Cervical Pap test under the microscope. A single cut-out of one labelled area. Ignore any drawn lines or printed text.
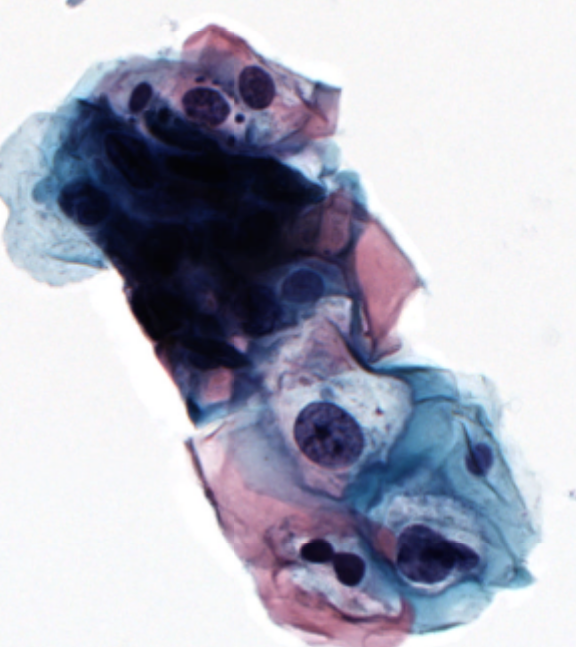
LSIL.